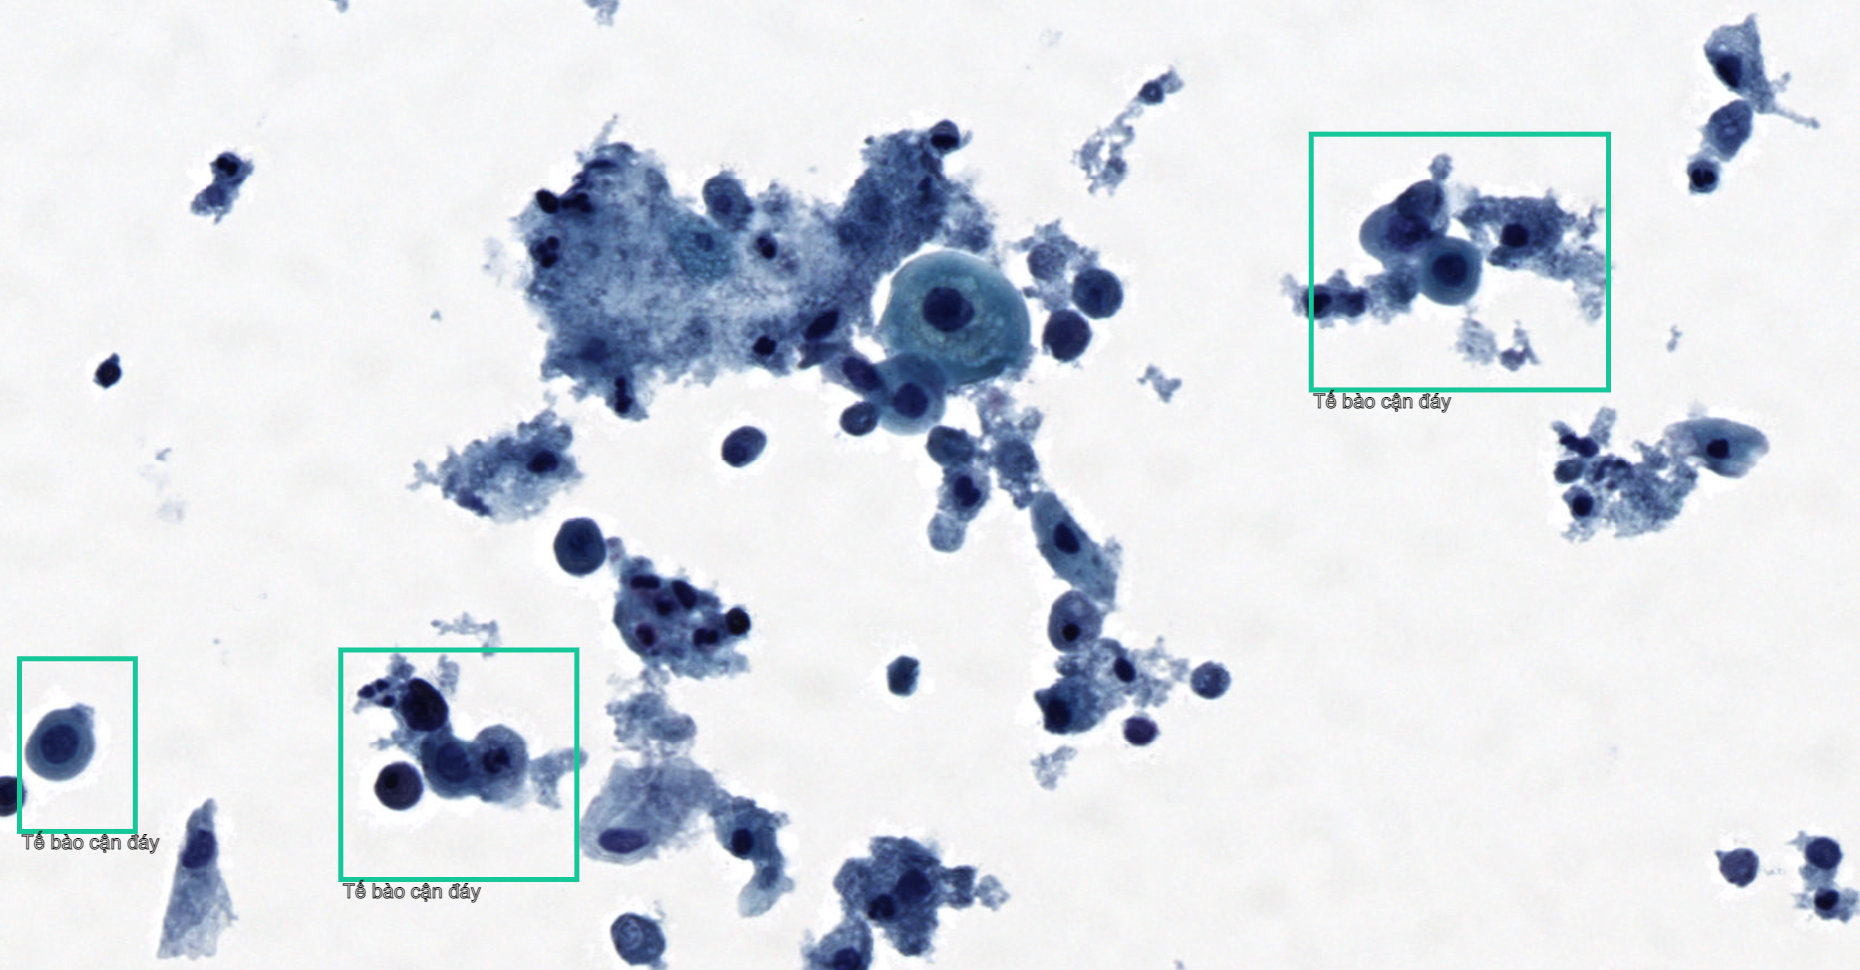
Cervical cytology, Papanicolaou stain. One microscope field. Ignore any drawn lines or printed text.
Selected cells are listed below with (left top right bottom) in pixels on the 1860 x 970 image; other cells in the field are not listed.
- (20 659 135 831): parabasal cell(s)
- (341 650 577 880): parabasal cell(s)
- (690 128 1289 803): parabasal cell(s)
- (1311 134 1608 390): parabasal cell(s)